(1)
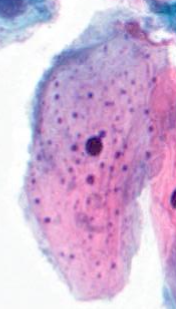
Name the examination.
Gynecologic cytology (Pap test).
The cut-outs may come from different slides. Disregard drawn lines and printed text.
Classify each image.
Interpretation: shift in flora suggestive of bacterial vaginosis.
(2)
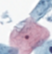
Superficial squamous cell(s). Category: normal cellular component.
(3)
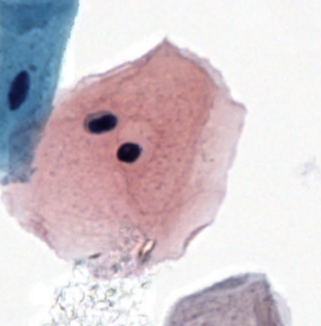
Superficial squamous cell(s). Category: normal cellular component.
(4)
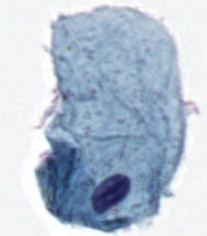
Intermediate squamous cell(s). Category: normal cellular component.